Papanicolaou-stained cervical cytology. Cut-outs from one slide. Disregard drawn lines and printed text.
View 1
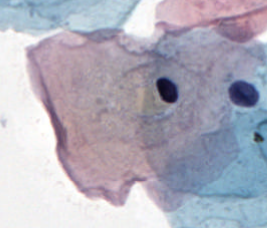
This shows superficial squamous cell(s).
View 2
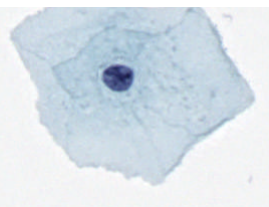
Seen here: intermediate squamous cell(s) (category: normal cellular component).
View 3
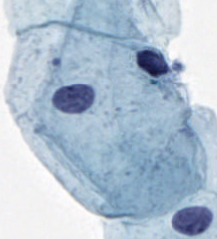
Interpretation: intermediate squamous cell(s).
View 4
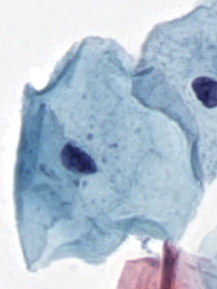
The finding here is intermediate squamous cell(s).
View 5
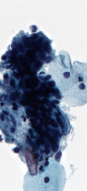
The finding here is endocervical cell(s).
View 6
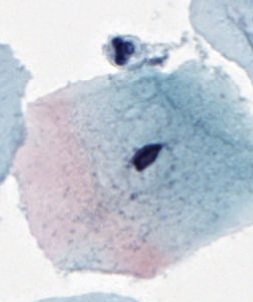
Seen here: superficial squamous cell(s) (category: normal cellular component).